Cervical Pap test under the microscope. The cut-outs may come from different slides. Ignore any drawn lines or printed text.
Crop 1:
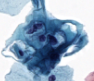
The finding here is LSIL.
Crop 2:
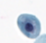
Interpretation: squamous metaplasia.
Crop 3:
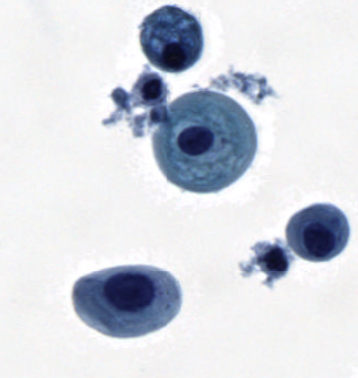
Parabasal cell(s).
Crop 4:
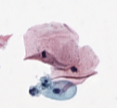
Seen here: superficial squamous cell(s) (category: normal cellular component).